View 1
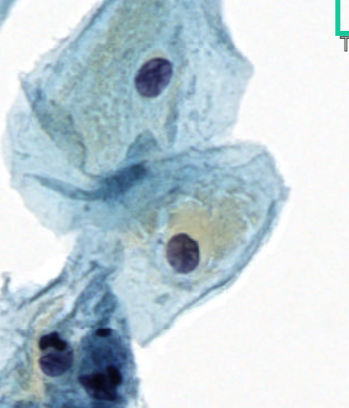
Pap test, light microscopy.
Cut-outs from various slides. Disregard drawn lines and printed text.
Finding: intermediate squamous cell(s)
Category: normal cellular component
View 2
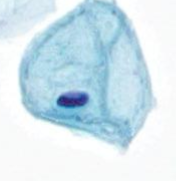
Finding: intermediate squamous cell(s)
Category: normal cellular component
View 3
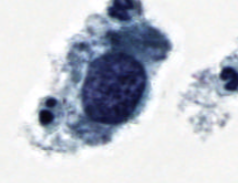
Finding: high-grade squamous intraepithelial lesion (HSIL)
Category: epithelial cell abnormality, squamous
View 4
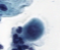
Finding: squamous metaplasia
Category: non-neoplastic finding